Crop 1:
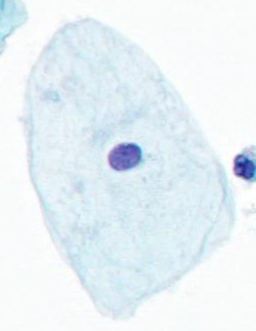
Cervical cytology, Papanicolaou stain.
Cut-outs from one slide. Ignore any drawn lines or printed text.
Finding: intermediate squamous cell(s)
Category: normal cellular component
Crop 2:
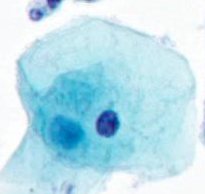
Finding: intermediate squamous cell(s)
Category: normal cellular component
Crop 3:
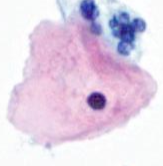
Finding: superficial squamous cell(s)
Category: normal cellular component
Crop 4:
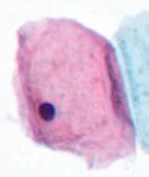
Finding: superficial squamous cell(s)
Category: normal cellular component